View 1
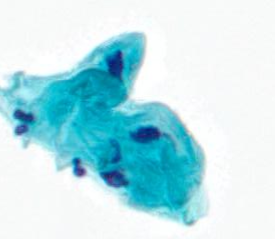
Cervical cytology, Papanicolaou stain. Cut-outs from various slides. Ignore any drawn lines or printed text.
Read as intermediate squamous cell(s).
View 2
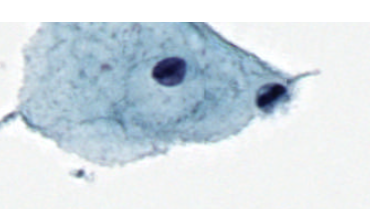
Interpretation: intermediate squamous cell(s).
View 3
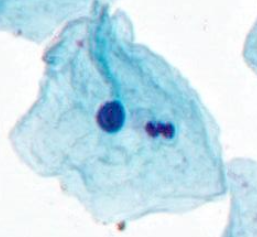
This shows superficial squamous cell(s).
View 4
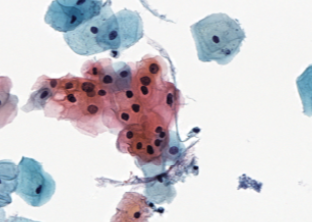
This shows low-grade squamous intraepithelial lesion (LSIL).
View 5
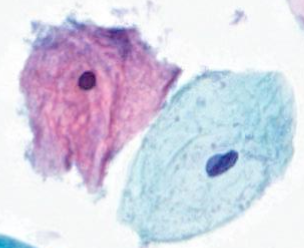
The finding here is superficial squamous cell(s).
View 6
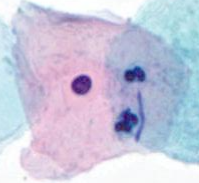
Interpretation: superficial squamous cell(s).
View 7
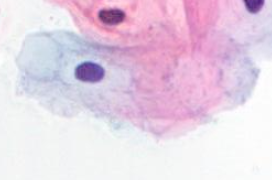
Intermediate squamous cell(s). Category: normal cellular component.
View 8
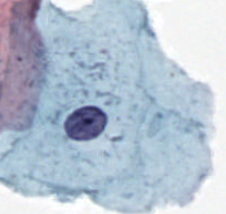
Seen here: intermediate squamous cell(s) (category: normal cellular component).